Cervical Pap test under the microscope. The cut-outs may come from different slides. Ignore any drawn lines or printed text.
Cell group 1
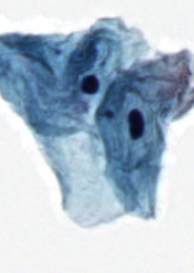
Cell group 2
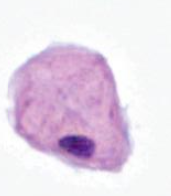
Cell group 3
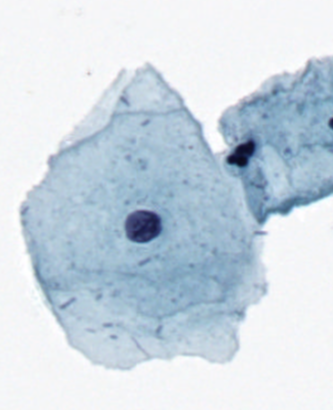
Cell group 1: superficial squamous cell(s)
Cell group 2: intermediate squamous cell(s)
Cell group 3: intermediate squamous cell(s)